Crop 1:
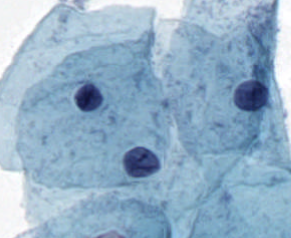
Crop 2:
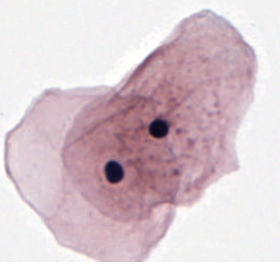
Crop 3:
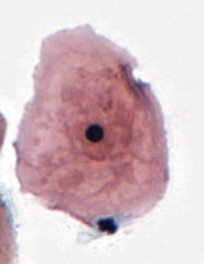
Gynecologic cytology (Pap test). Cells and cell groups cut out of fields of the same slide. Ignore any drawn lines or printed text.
Crop 1: intermediate squamous cell(s)
Crop 2: superficial squamous cell(s)
Crop 3: superficial squamous cell(s)